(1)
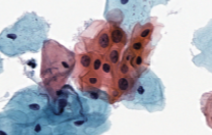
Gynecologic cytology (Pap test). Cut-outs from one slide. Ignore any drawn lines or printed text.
The finding here is ASC-US.
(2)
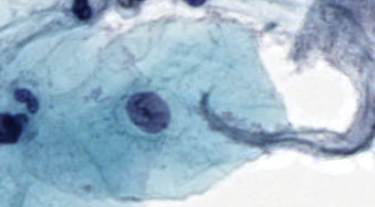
This shows intermediate squamous cell(s).
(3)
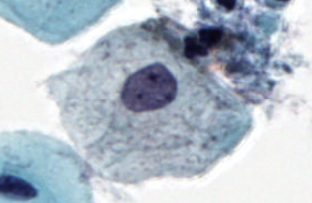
Read as intermediate squamous cell(s).